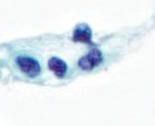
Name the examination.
Cervical cytology, Papanicolaou stain.
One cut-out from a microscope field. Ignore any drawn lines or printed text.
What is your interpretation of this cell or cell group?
Polymorphonuclear neutrophil(s).